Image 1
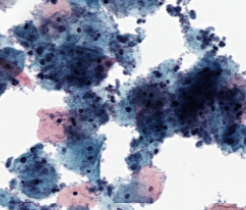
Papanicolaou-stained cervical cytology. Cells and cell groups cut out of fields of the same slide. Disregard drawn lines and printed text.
Shift in flora suggestive of bacterial vaginosis.
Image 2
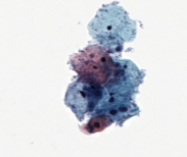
The finding here is shift in flora suggestive of bacterial vaginosis.
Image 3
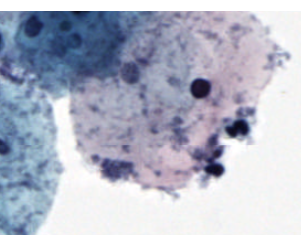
This shows shift in flora suggestive of bacterial vaginosis.
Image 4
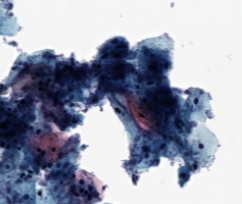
Seen here: shift in flora suggestive of bacterial vaginosis (category: organism).
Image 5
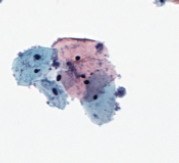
Shift in flora suggestive of bacterial vaginosis.
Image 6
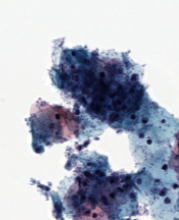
Interpretation: shift in flora suggestive of bacterial vaginosis.
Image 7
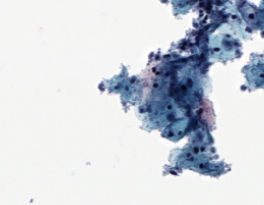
Seen here: shift in flora suggestive of bacterial vaginosis (category: organism).
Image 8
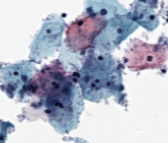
Shift in flora suggestive of bacterial vaginosis. Category: organism.